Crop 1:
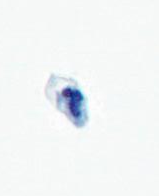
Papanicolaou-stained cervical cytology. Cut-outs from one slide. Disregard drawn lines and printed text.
{"finding": "neutrophil(s)"}
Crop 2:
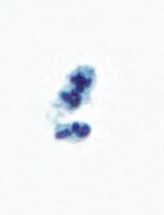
{"finding": "neutrophil(s)"}
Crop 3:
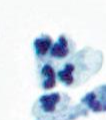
{"finding": "neutrophil(s)"}